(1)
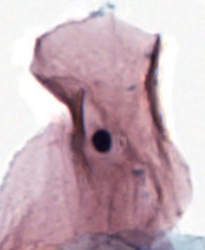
Gynecologic cytology (Pap test).
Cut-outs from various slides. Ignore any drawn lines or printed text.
Superficial squamous cell(s). Category: normal cellular component.
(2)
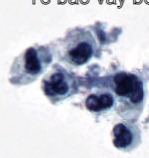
Polymorphonuclear neutrophil(s).
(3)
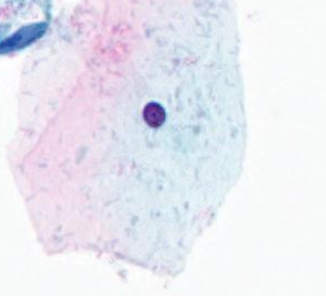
Superficial squamous cell(s).
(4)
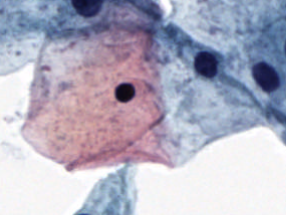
Interpretation: superficial squamous cell(s).
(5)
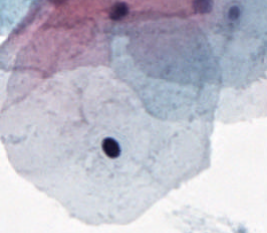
Superficial squamous cell(s). Category: normal cellular component.
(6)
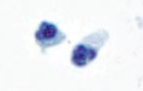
Read as polymorphonuclear neutrophil(s).
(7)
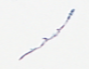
The finding here is Candida spp.
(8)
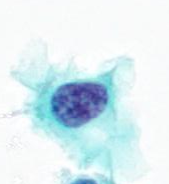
Read as atypical squamous cells, cannot exclude HSIL (ASC-H).